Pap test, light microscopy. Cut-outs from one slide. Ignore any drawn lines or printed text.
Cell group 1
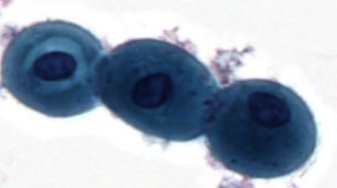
Interpretation: parabasal cell(s).
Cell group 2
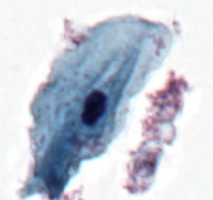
Intermediate squamous cell(s).
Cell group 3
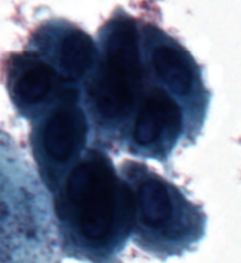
Interpretation: endocervical cell(s).
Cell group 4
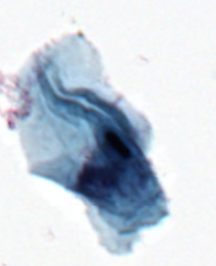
Read as superficial squamous cell(s).